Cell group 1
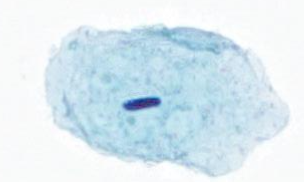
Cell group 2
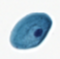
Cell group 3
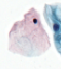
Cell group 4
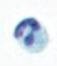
Cervical cytology, Papanicolaou stain.
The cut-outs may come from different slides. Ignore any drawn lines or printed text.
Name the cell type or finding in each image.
Cell group 1: superficial squamous cell(s)
Cell group 2: squamous metaplasia
Cell group 3: superficial squamous cell(s)
Cell group 4: neutrophil(s)